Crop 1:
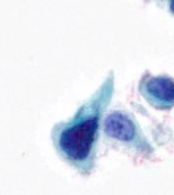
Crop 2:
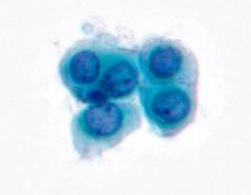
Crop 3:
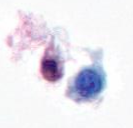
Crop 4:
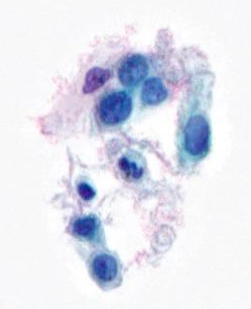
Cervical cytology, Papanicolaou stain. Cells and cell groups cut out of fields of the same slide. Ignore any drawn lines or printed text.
{"crop_1": "HSIL", "crop_2": "HSIL", "crop_3": "HSIL", "crop_4": "HSIL"}